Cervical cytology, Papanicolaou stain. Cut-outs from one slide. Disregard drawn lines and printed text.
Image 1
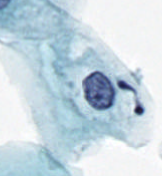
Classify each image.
Intermediate squamous cell(s).
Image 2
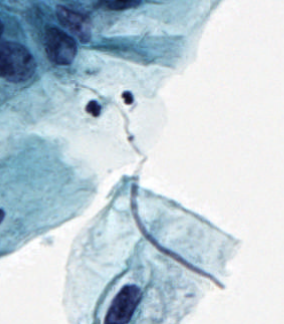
Read as fungal organisms morphologically consistent with Candida spp.
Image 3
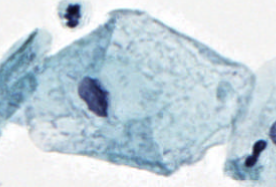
Read as intermediate squamous cell(s).
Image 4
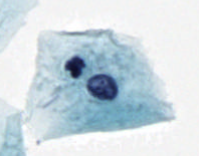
Seen here: intermediate squamous cell(s) (category: normal cellular component).
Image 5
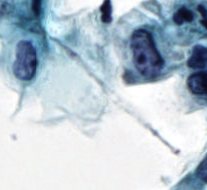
Fungal organisms morphologically consistent with Candida spp.
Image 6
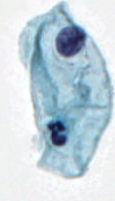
The finding here is intermediate squamous cell(s).